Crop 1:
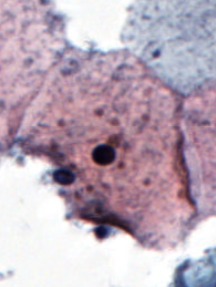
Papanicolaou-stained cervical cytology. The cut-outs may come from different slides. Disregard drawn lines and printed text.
Finding: superficial squamous cell(s)
Category: normal cellular component
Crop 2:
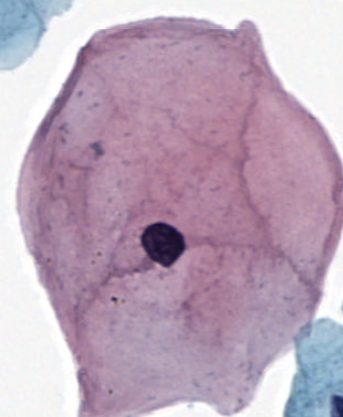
Finding: superficial squamous cell(s)
Category: normal cellular component
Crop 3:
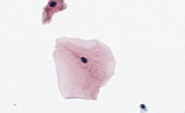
Finding: superficial squamous cell(s)
Category: normal cellular component
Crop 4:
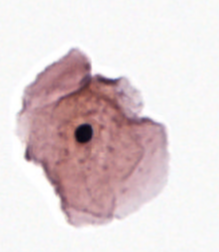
Finding: superficial squamous cell(s)
Category: normal cellular component